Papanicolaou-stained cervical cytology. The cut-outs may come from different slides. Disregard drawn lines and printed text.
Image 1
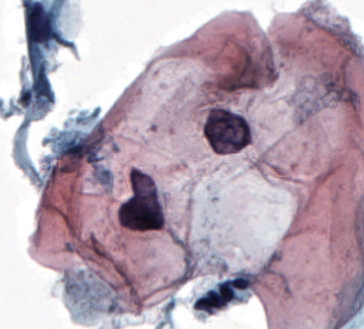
Finding: superficial squamous cell(s)
Category: normal cellular component
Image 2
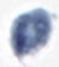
Finding: Trichomonas vaginalis
Category: organism
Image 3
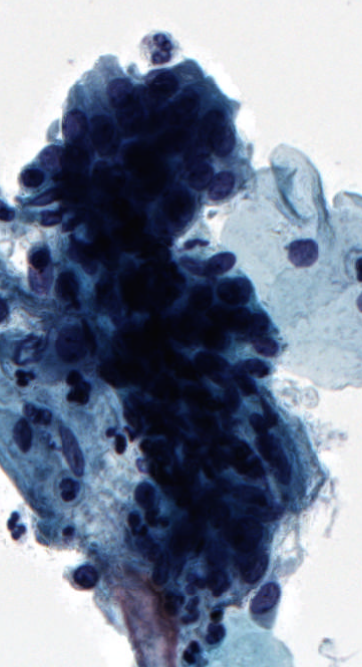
Finding: endocervical glandular cell(s)
Category: normal cellular component